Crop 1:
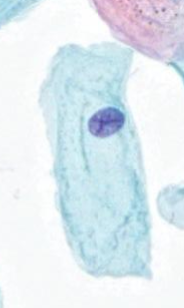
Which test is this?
Papanicolaou-stained cervical cytology.
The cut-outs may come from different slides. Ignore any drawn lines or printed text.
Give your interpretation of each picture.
The finding here is intermediate squamous cell(s).
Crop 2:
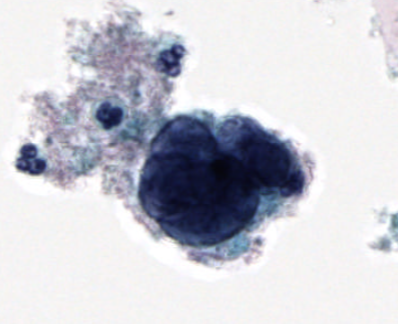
Read as cellular changes consistent with herpes simplex virus.
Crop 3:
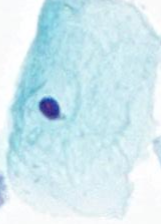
Superficial squamous cell(s).
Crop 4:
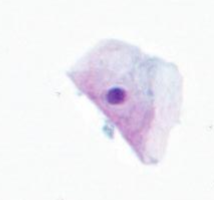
This shows superficial squamous cell(s).
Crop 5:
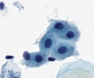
Squamous metaplasia.
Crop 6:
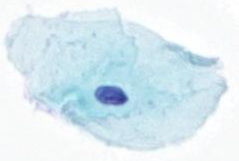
Read as intermediate squamous cell(s).
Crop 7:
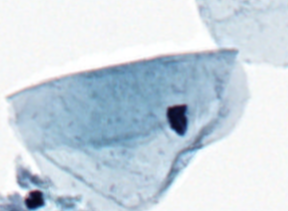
Interpretation: superficial squamous cell(s).
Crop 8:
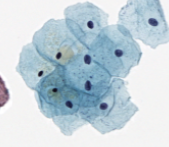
Interpretation: intermediate squamous cell(s).